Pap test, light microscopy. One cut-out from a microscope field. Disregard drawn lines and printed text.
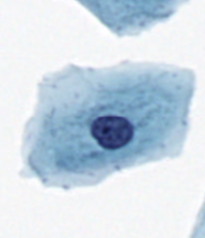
Intermediate squamous cell(s). Category: normal cellular component.